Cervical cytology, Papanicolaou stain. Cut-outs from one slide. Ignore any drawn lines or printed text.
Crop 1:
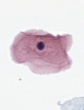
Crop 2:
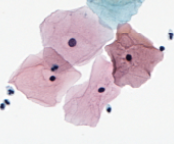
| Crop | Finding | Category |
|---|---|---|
| 1 | superficial squamous cell(s) | normal cellular component |
| 2 | superficial squamous cell(s) | normal cellular component |